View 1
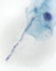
Gynecologic cytology (Pap test).
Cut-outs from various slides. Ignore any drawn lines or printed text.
Interpretation: Candida spp.
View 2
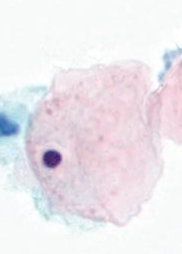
Superficial squamous cell(s).
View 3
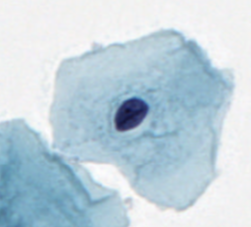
Interpretation: intermediate squamous cell(s).
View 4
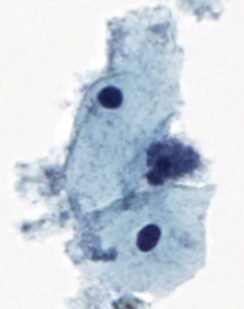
This shows intermediate squamous cell(s).
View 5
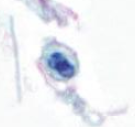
Interpretation: neutrophil(s).
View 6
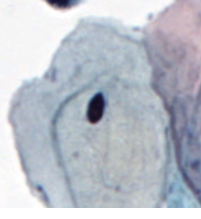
Superficial squamous cell(s). Category: normal cellular component.